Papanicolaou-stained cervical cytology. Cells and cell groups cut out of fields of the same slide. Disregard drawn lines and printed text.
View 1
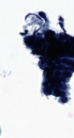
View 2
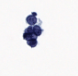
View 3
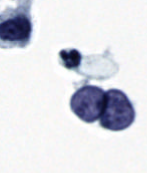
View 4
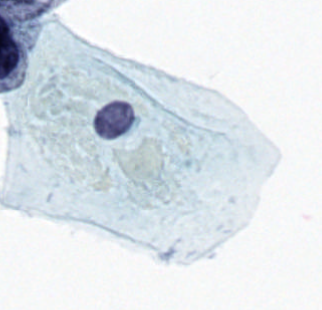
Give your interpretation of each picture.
View 1: ASC-H
View 2: high-grade squamous intraepithelial lesion (HSIL)
View 3: high-grade squamous intraepithelial lesion (HSIL)
View 4: intermediate squamous cell(s)